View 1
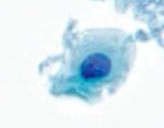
Papanicolaou-stained cervical cytology.
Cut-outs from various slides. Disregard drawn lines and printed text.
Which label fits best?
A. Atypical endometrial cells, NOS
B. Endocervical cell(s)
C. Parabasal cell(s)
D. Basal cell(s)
C. Parabasal cell(s)
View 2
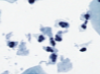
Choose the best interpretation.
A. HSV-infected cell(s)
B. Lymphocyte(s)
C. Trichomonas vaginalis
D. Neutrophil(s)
D. Neutrophil(s)